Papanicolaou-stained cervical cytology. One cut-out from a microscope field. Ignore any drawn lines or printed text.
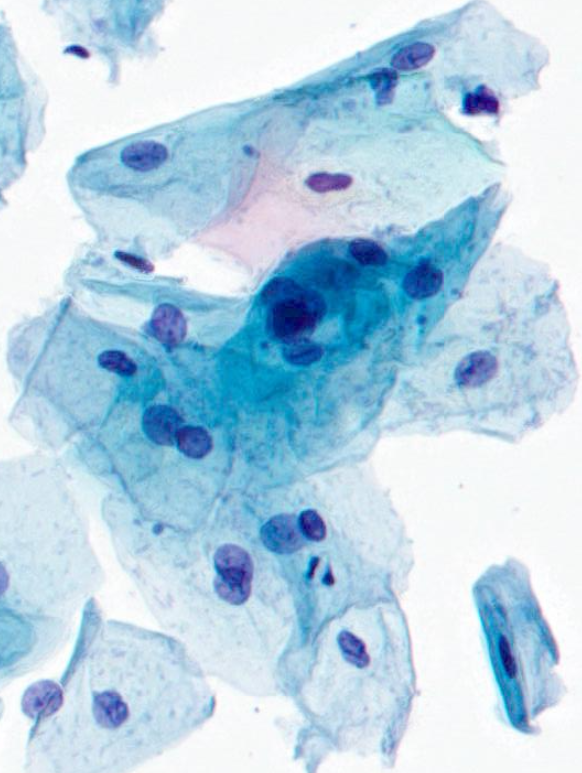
Read as intermediate squamous cell(s).